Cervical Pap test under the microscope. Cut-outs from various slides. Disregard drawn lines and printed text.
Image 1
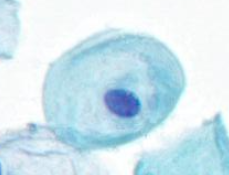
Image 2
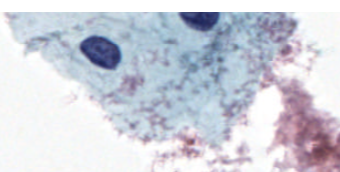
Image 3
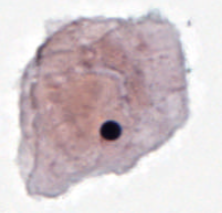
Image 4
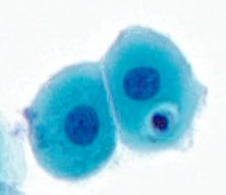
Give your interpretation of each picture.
Image 1: intermediate squamous cell(s)
Image 2: intermediate squamous cell(s)
Image 3: superficial squamous cell(s)
Image 4: parabasal cell(s)